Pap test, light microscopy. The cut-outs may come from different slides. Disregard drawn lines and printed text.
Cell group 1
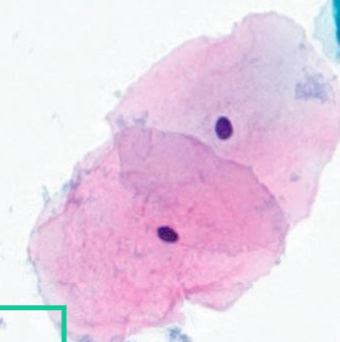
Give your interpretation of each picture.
Interpretation: superficial squamous cell(s).
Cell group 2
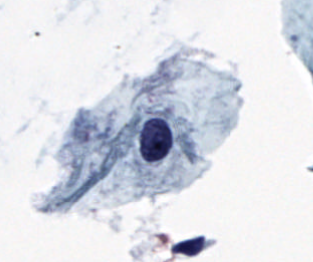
Read as intermediate squamous cell(s).
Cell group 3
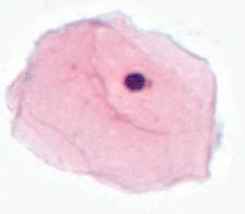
Superficial squamous cell(s).
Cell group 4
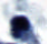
The finding here is polymorphonuclear neutrophil(s).
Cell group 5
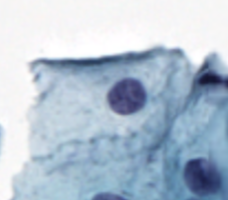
Interpretation: intermediate squamous cell(s).
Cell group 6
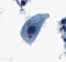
Parabasal cell(s).